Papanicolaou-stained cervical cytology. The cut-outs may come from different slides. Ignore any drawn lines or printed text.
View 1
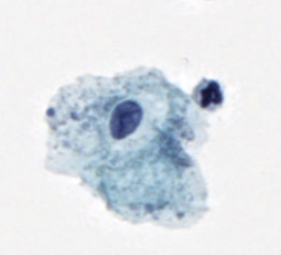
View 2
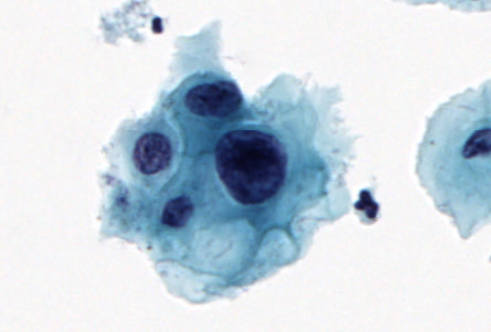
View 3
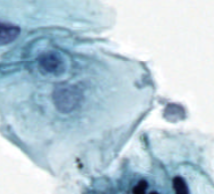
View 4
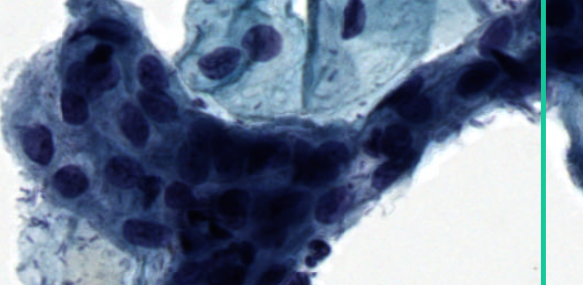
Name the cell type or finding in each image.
View 1: intermediate squamous cell(s)
View 2: low-grade squamous intraepithelial lesion (LSIL)
View 3: intermediate squamous cell(s)
View 4: squamous metaplasia